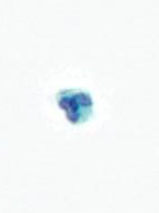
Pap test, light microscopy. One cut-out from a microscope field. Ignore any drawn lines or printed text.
This shows polymorphonuclear neutrophil(s).